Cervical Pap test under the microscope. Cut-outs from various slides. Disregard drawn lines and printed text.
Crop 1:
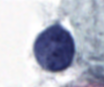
Finding: parabasal cell(s)
Category: normal cellular component
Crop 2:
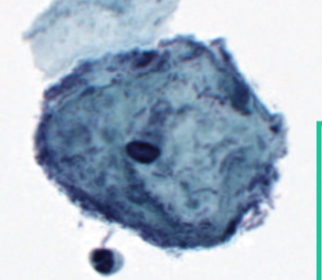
Finding: superficial squamous cell(s)
Category: normal cellular component
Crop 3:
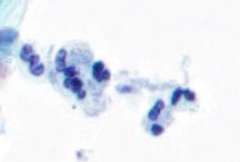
Finding: polymorphonuclear neutrophil(s)
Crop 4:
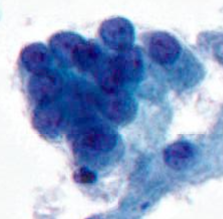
Finding: endocervical glandular cell(s)
Category: normal cellular component
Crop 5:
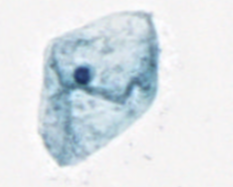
Finding: superficial squamous cell(s)
Category: normal cellular component